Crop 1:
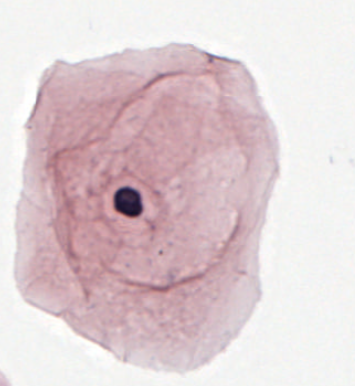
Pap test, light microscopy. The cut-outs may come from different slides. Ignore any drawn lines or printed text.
This shows superficial squamous cell(s).
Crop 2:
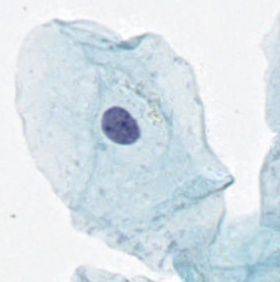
This shows intermediate squamous cell(s).
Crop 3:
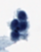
This shows basal cell(s).
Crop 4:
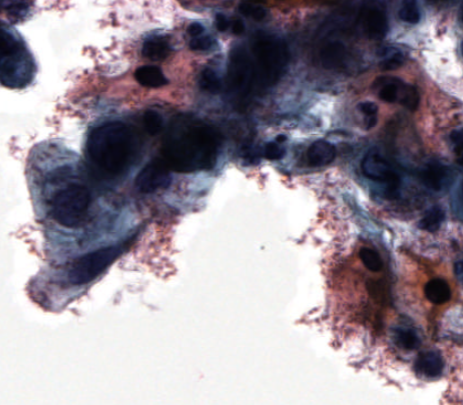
Read as squamous cell carcinoma.
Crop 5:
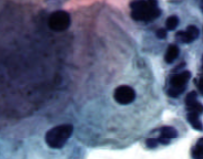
Superficial squamous cell(s).